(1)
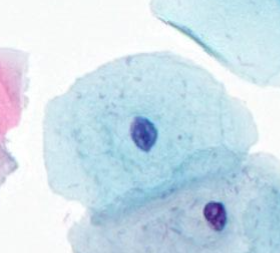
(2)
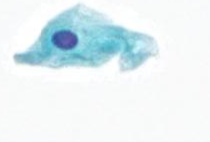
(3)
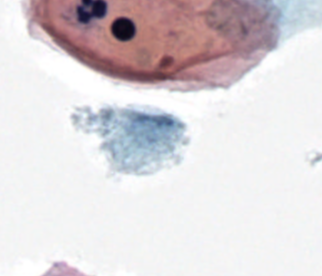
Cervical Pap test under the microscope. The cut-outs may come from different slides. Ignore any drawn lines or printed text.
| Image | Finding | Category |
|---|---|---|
| 1 | intermediate squamous cell(s) | normal cellular component |
| 2 | intermediate squamous cell(s) | normal cellular component |
| 3 | Trichomonas vaginalis | organism |